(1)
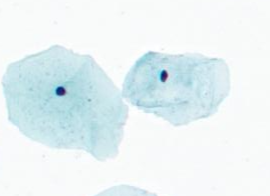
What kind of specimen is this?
Pap test, light microscopy.
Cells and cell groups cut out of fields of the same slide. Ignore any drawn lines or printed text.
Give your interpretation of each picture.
The finding here is superficial squamous cell(s).
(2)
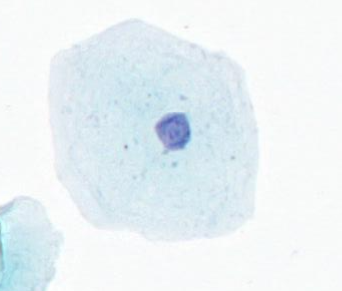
This shows intermediate squamous cell(s).
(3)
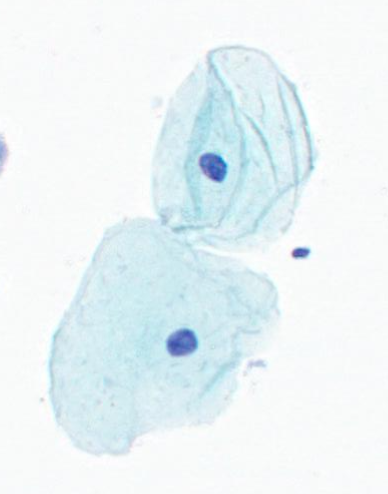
Intermediate squamous cell(s). Category: normal cellular component.
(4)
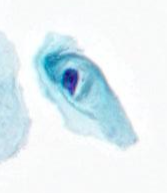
Interpretation: ASC-US.
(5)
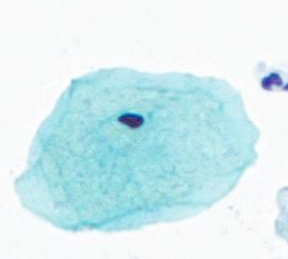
Seen here: superficial squamous cell(s) (category: normal cellular component).
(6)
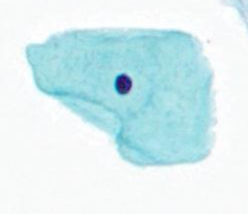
This shows superficial squamous cell(s).
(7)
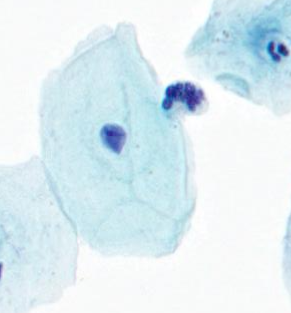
Interpretation: intermediate squamous cell(s).
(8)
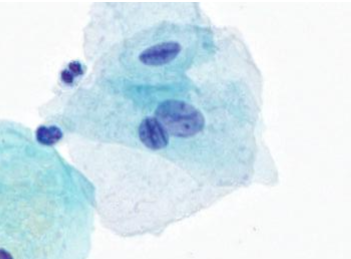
Intermediate squamous cell(s).